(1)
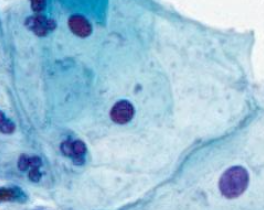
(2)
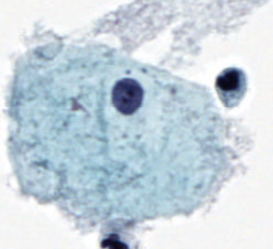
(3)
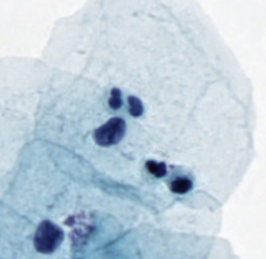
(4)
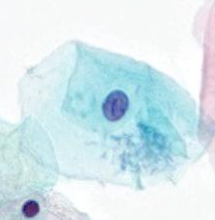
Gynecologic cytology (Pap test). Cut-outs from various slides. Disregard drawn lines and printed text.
Image 1: superficial squamous cell(s)
Image 2: intermediate squamous cell(s)
Image 3: intermediate squamous cell(s)
Image 4: intermediate squamous cell(s)